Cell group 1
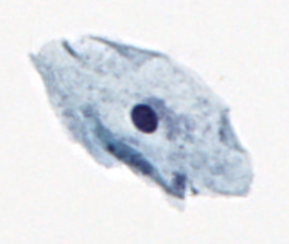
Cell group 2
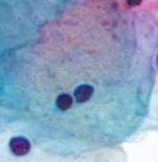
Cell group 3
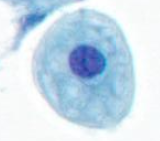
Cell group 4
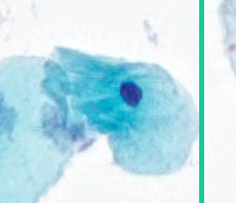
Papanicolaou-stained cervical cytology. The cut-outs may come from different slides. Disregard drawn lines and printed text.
Cell group 1: superficial squamous cell(s)
Cell group 2: superficial squamous cell(s)
Cell group 3: intermediate squamous cell(s)
Cell group 4: intermediate squamous cell(s)